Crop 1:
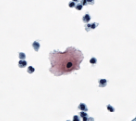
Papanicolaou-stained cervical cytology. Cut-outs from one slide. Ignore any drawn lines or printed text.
Superficial squamous cell(s).
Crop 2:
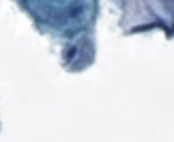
Seen here: Trichomonas vaginalis (category: organism).
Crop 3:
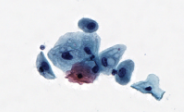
The finding here is squamous metaplasia.
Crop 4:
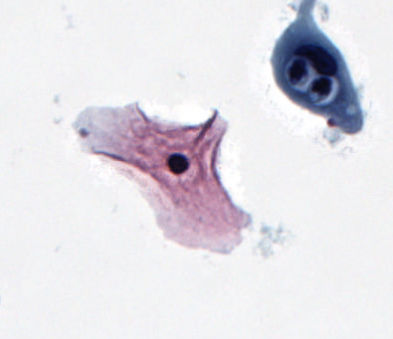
Seen here: superficial squamous cell(s) (category: normal cellular component).
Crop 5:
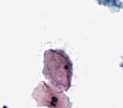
Interpretation: superficial squamous cell(s).
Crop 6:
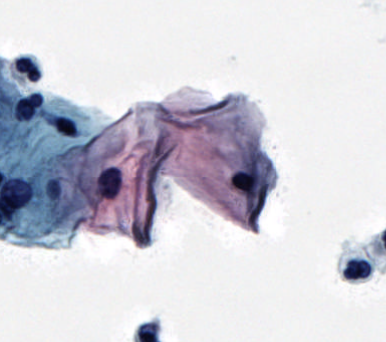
Read as superficial squamous cell(s).